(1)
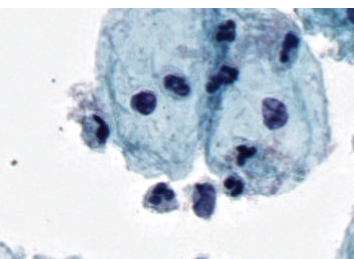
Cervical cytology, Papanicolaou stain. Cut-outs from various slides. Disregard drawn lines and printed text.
Finding: intermediate squamous cell(s)
Category: normal cellular component
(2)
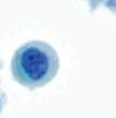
Finding: parabasal cell(s)
Category: normal cellular component
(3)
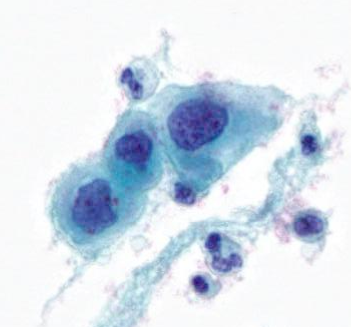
Finding: atypical squamous cells, cannot exclude HSIL (ASC-H)
Category: epithelial cell abnormality, squamous
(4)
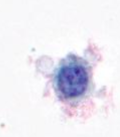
Finding: HSIL
Category: epithelial cell abnormality, squamous